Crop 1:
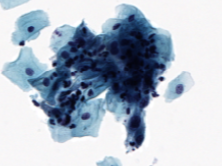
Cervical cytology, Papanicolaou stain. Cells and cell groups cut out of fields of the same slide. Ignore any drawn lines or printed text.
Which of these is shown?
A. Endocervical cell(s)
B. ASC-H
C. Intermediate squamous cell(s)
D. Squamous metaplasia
B. ASC-H
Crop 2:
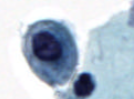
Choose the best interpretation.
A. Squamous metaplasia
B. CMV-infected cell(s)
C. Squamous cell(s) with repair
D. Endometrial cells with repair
A. Squamous metaplasia
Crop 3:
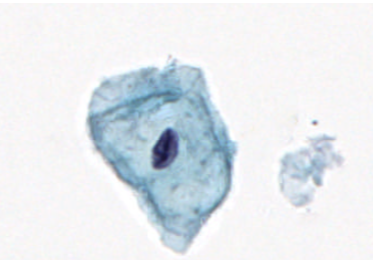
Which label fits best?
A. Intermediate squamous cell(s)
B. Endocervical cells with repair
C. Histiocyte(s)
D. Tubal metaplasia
A. Intermediate squamous cell(s)